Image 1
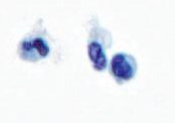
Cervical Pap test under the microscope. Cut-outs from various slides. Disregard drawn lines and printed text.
Finding: polymorphonuclear neutrophil(s)
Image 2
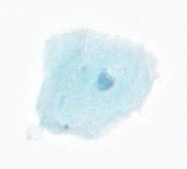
Finding: superficial squamous cell(s)
Category: normal cellular component
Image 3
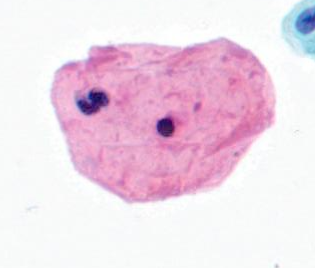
Finding: superficial squamous cell(s)
Category: normal cellular component
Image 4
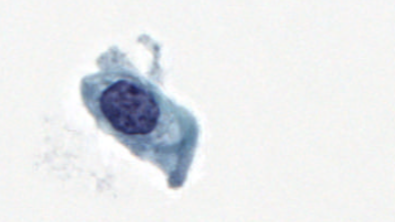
Finding: squamous metaplasia
Category: non-neoplastic finding